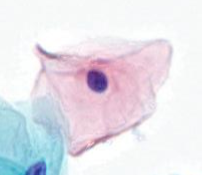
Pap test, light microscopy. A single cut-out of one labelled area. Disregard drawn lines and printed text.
This shows superficial squamous cell(s).